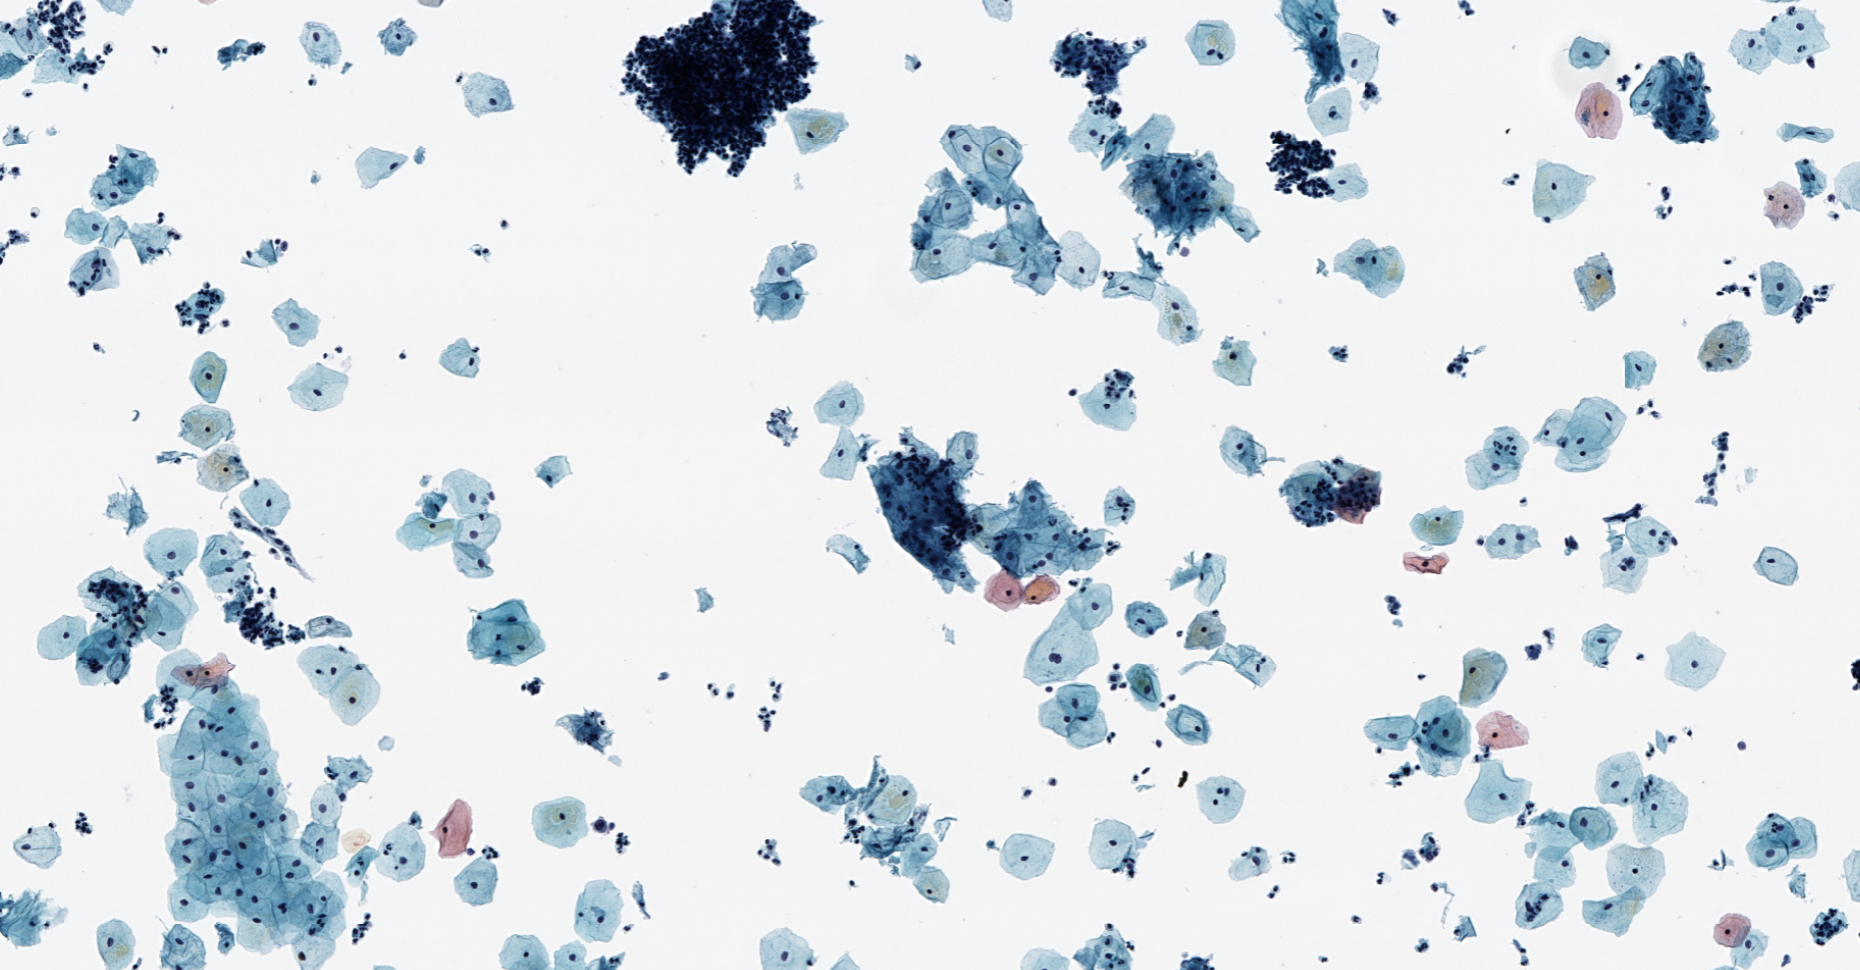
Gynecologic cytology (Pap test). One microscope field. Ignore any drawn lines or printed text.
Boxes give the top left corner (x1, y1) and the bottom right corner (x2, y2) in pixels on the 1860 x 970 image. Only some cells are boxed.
- x1=115, y1=717, x2=392, y2=934: intermediate squamous cell(s)
- x1=432, y1=788, x2=480, y2=869: superficial squamous cell(s)
- x1=490, y1=775, x2=661, y2=961: intermediate squamous cell(s)
- x1=776, y1=749, x2=968, y2=918: intermediate squamous cell(s)
- x1=888, y1=124, x2=1111, y2=304: intermediate squamous cell(s)
- x1=976, y1=457, x2=1136, y2=589: intermediate squamous cell(s)
- x1=1010, y1=626, x2=1245, y2=789: intermediate squamous cell(s)
- x1=1474, y1=705, x2=1534, y2=760: superficial squamous cell(s)
- x1=1481, y1=385, x2=1670, y2=571: intermediate squamous cell(s)
- x1=1509, y1=757, x2=1687, y2=927: intermediate squamous cell(s)
- x1=1555, y1=82, x2=1638, y2=153: superficial squamous cell(s)